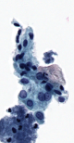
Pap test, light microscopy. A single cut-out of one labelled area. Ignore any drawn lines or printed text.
This shows high-grade squamous intraepithelial lesion (HSIL).